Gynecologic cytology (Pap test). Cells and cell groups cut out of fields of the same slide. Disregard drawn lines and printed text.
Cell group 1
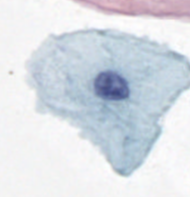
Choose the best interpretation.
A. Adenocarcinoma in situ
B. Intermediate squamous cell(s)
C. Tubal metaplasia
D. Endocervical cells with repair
B. Intermediate squamous cell(s)
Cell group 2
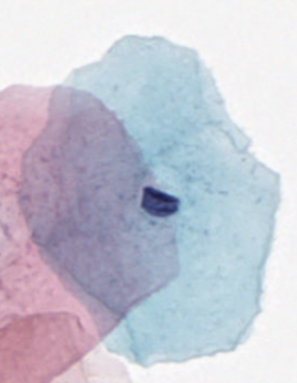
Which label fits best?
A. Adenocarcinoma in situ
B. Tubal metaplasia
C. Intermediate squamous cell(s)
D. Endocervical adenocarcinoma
C. Intermediate squamous cell(s)